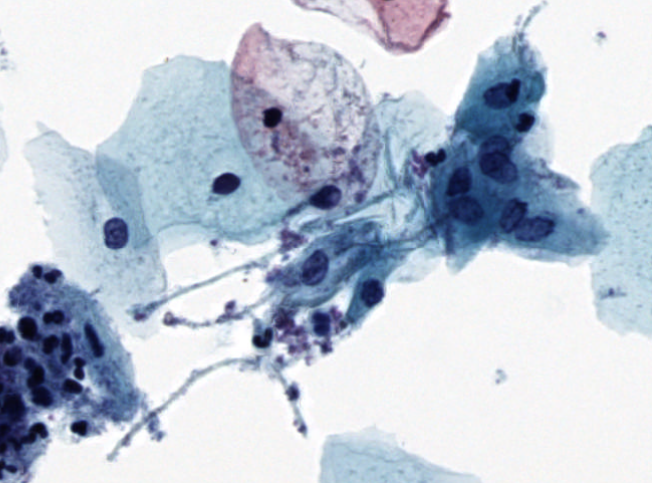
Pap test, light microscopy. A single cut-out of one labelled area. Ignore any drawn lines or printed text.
Superficial squamous cell(s).